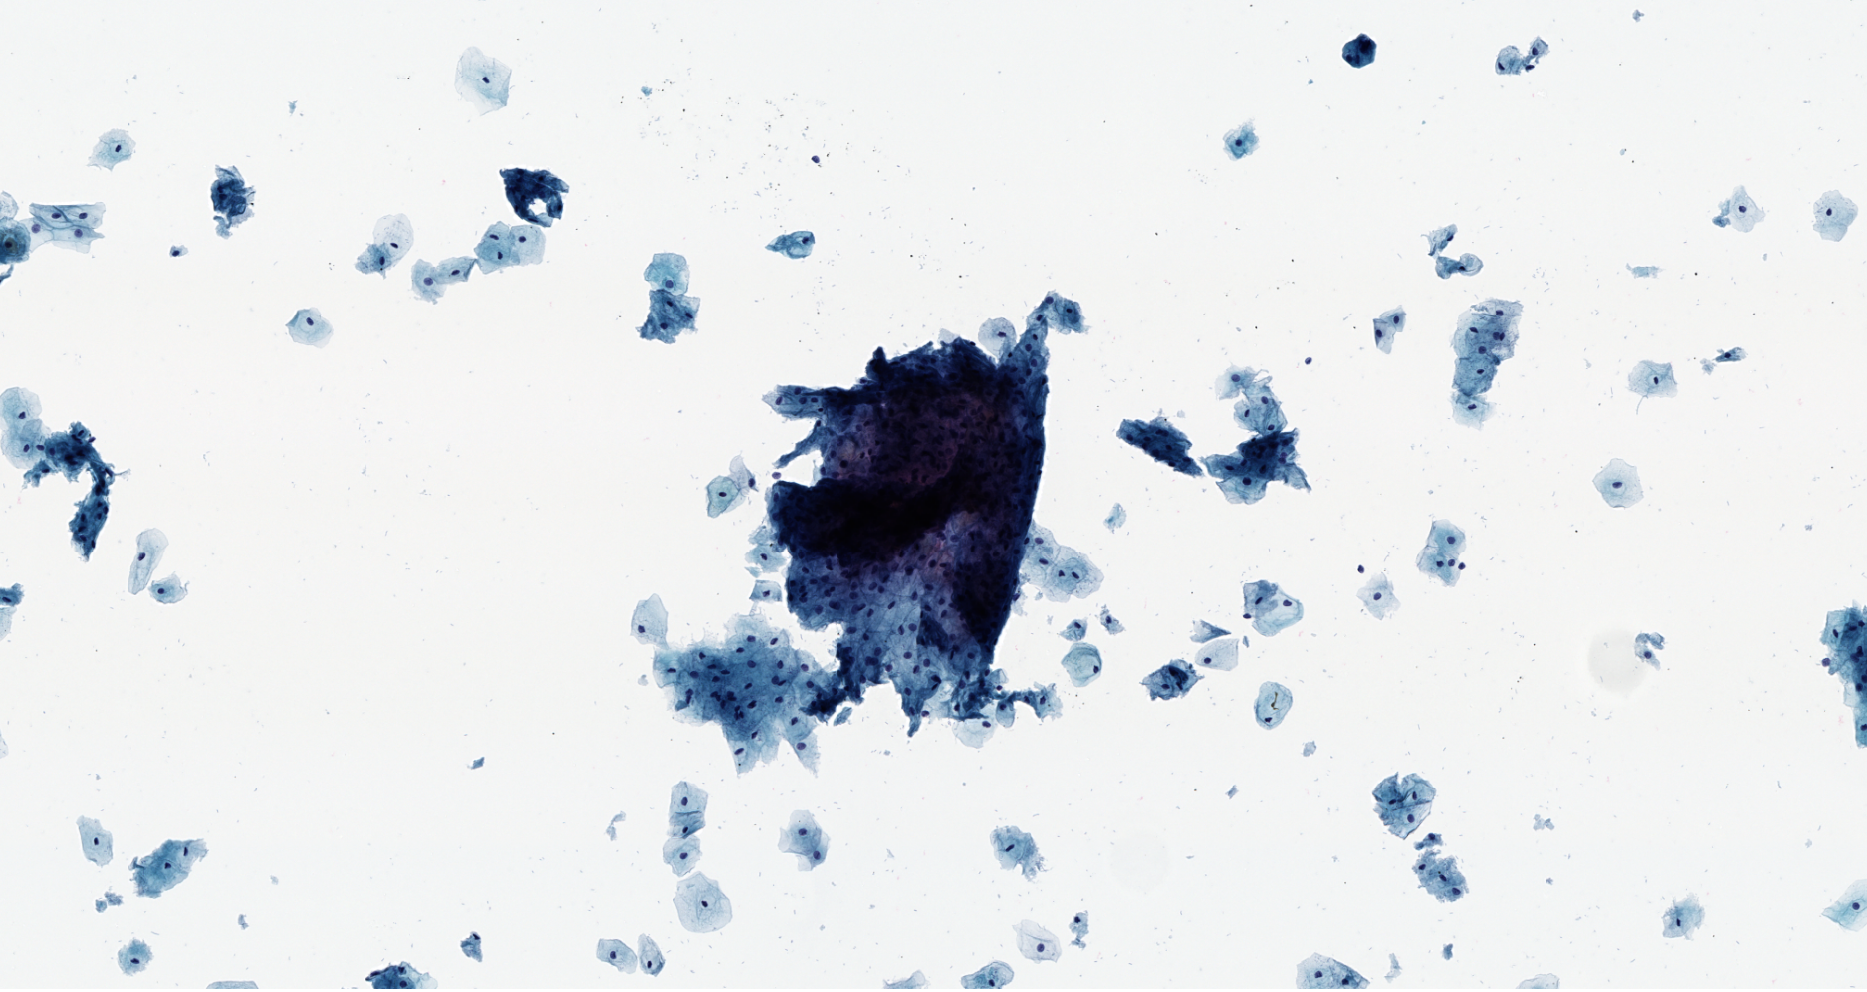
Gynecologic cytology (Pap test).
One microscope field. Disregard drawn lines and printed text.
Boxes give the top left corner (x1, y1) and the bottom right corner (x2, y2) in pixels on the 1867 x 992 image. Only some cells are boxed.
1. Superficial squamous cell(s): x1=338, y1=178, x2=602, y2=337
2. Superficial squamous cell(s): x1=608, y1=746, x2=783, y2=941